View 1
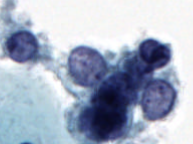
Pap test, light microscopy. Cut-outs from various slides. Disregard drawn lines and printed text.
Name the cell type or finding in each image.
Seen here: atypical squamous cells, cannot exclude HSIL (ASC-H) (category: epithelial cell abnormality, squamous).
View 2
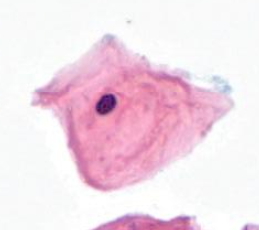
This shows superficial squamous cell(s).